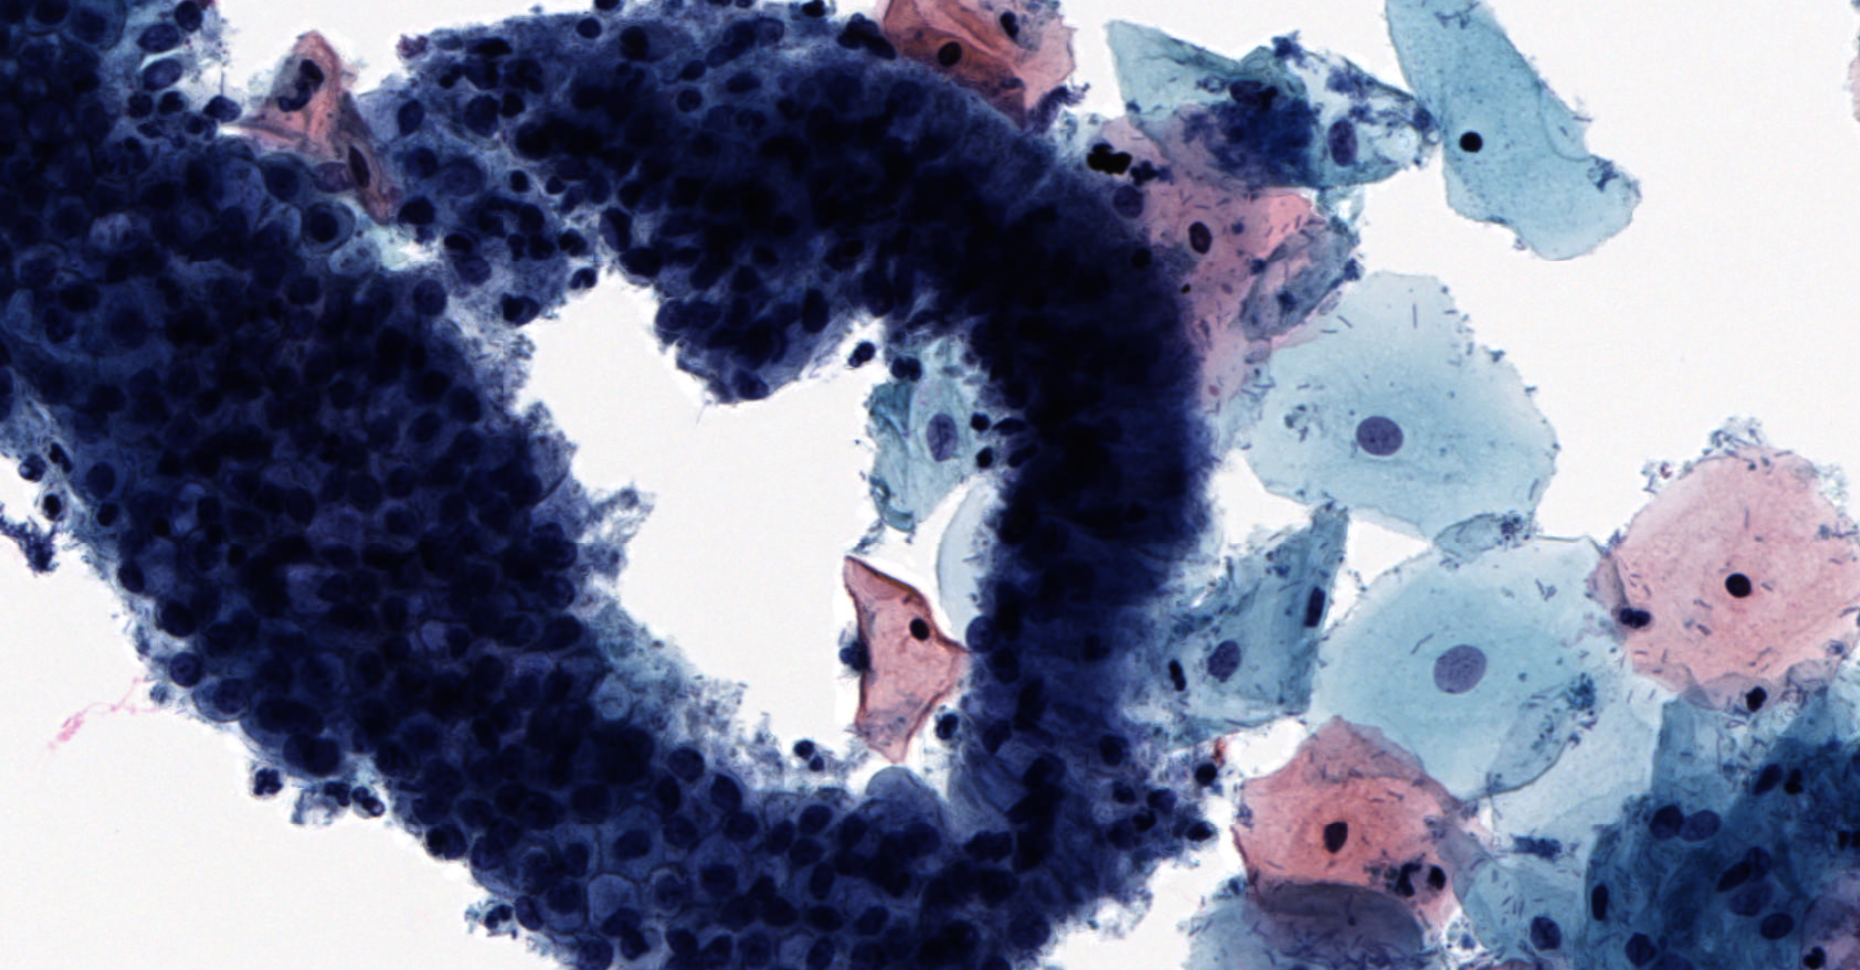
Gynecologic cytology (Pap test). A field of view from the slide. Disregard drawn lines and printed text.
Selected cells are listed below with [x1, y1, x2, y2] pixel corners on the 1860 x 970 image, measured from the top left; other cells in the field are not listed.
- [1254, 272, 1604, 805]: intermediate squamous cell(s)
- [1359, 0, 1698, 278]: superficial squamous cell(s)
- [1624, 418, 1860, 724]: superficial squamous cell(s)